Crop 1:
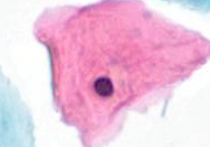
Pap test, light microscopy.
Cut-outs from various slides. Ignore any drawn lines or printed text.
Interpretation: superficial squamous cell(s).
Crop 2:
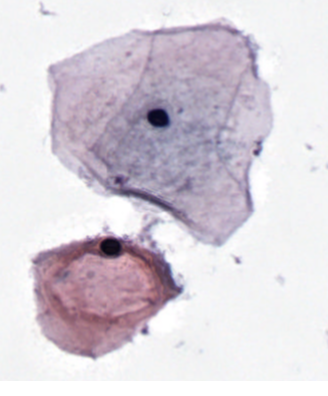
This shows superficial squamous cell(s).
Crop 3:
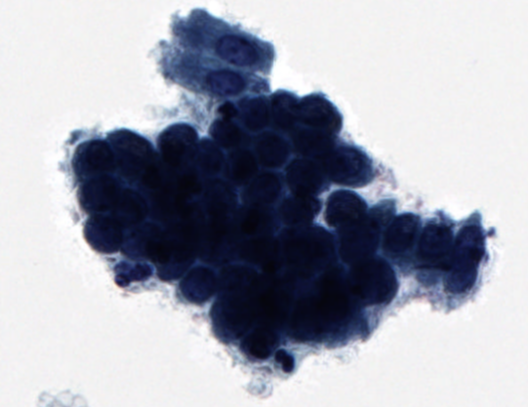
Read as endocervical glandular cell(s).
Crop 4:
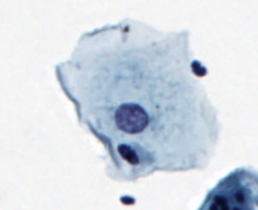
Intermediate squamous cell(s). Category: normal cellular component.
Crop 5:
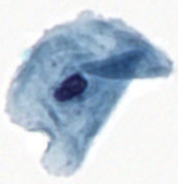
The finding here is intermediate squamous cell(s).
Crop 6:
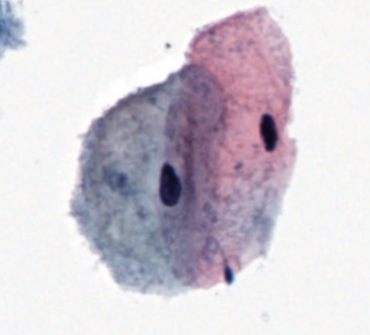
The finding here is Gardnerella vaginalis.
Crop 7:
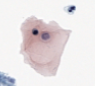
The finding here is superficial squamous cell(s).
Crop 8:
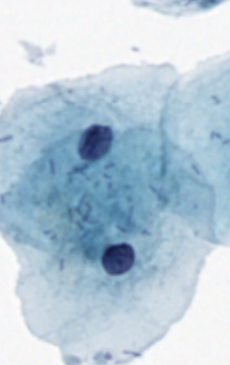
Read as intermediate squamous cell(s).